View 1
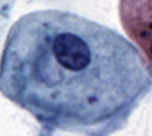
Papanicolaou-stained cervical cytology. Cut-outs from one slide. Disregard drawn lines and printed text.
Finding: ASC-US
Category: epithelial cell abnormality, squamous
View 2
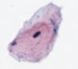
Finding: superficial squamous cell(s)
Category: normal cellular component
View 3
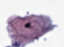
Finding: superficial squamous cell(s)
Category: normal cellular component
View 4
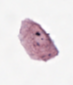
Finding: superficial squamous cell(s)
Category: normal cellular component
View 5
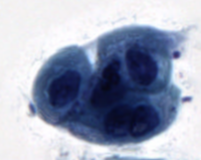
Finding: ASC-US
Category: epithelial cell abnormality, squamous